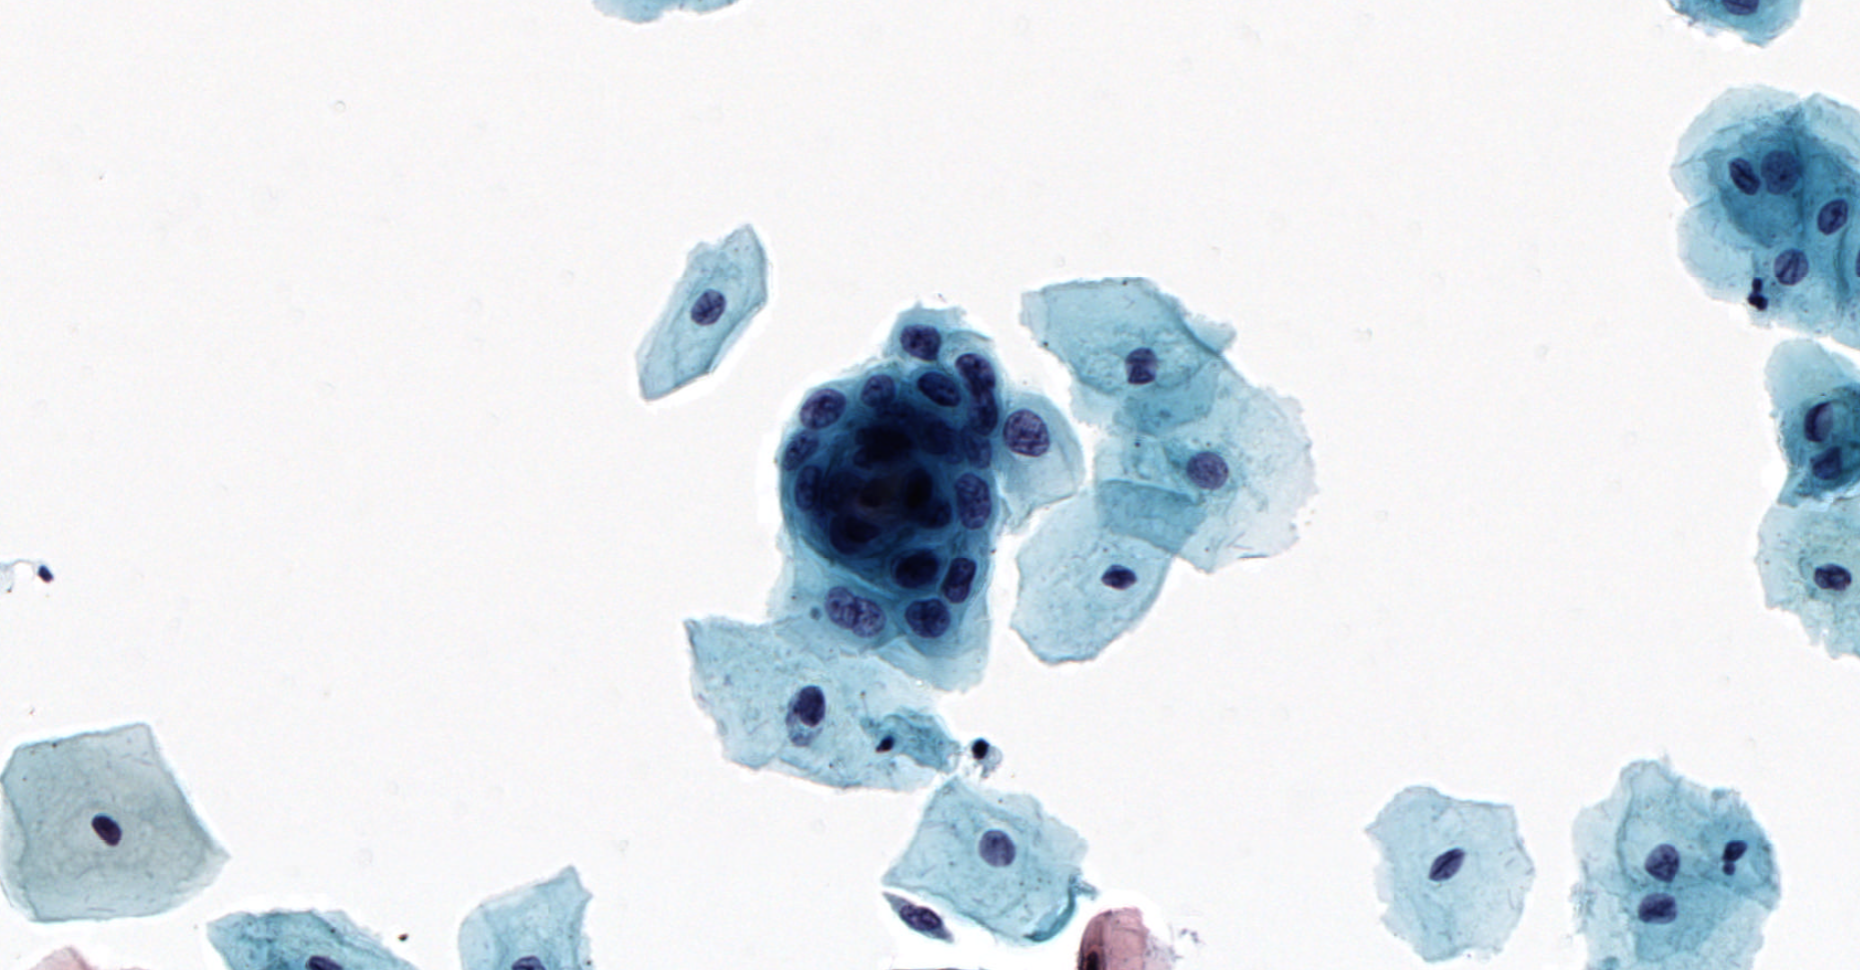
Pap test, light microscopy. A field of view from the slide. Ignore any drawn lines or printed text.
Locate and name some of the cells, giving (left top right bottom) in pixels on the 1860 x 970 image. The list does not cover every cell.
1. Intermediate squamous cell(s): (0 657 277 945)
2. Intermediate squamous cell(s): (553 187 780 410)
3. LSIL: (767 285 1086 696)
4. Intermediate squamous cell(s): (878 751 1139 952)
5. Intermediate squamous cell(s): (1101 302 1423 619)
6. Intermediate squamous cell(s): (1322 740 1563 970)